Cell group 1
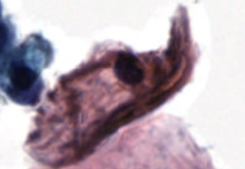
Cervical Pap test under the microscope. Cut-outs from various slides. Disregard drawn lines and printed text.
This shows superficial squamous cell(s).
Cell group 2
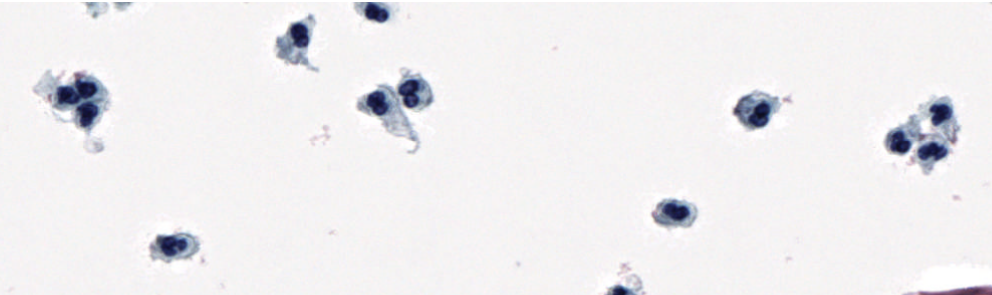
The finding here is polymorphonuclear neutrophil(s).
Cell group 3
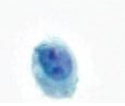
Read as squamous metaplasia.
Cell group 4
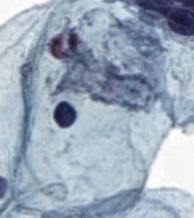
The finding here is superficial squamous cell(s).
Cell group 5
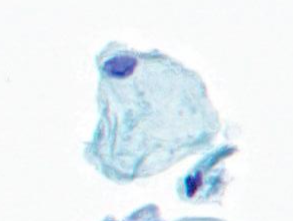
The finding here is intermediate squamous cell(s).
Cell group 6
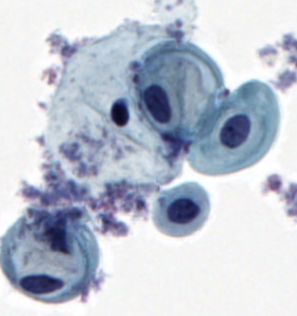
Parabasal cell(s). Category: normal cellular component.